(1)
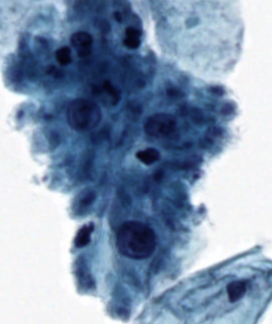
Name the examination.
Gynecologic cytology (Pap test).
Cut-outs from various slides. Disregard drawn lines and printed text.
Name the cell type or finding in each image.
Trichomonas vaginalis. Category: organism.
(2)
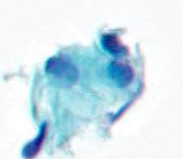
Read as squamous metaplasia.
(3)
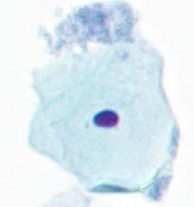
Intermediate squamous cell(s).
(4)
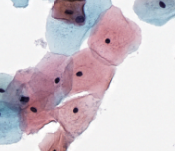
Seen here: superficial squamous cell(s) (category: normal cellular component).
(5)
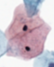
The finding here is superficial squamous cell(s).
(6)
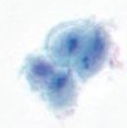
Trichomonas vaginalis. Category: organism.